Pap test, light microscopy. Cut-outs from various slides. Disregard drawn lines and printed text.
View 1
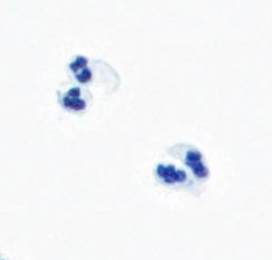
{"finding": "neutrophil(s)"}
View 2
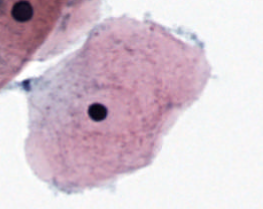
{"finding": "superficial squamous cell(s)", "category": "normal cellular component"}
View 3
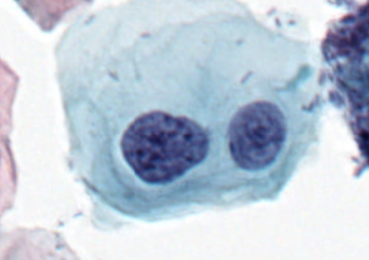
{"finding": "LSIL", "category": "epithelial cell abnormality, squamous"}
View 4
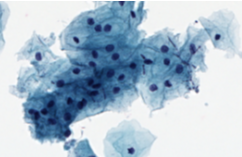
{"finding": "Candida spp.", "category": "organism"}